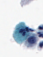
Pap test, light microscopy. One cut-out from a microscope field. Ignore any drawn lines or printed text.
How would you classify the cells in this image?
This shows atypical squamous cells of undetermined significance (ASC-US).